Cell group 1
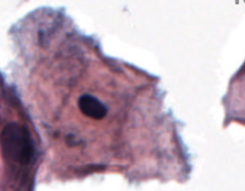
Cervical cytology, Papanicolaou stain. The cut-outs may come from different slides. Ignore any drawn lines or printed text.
Seen here: superficial squamous cell(s) (category: normal cellular component).
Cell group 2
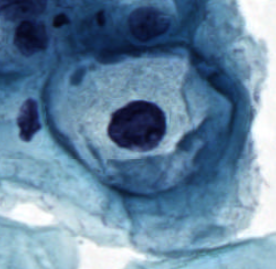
Seen here: low-grade squamous intraepithelial lesion (LSIL) (category: epithelial cell abnormality, squamous).
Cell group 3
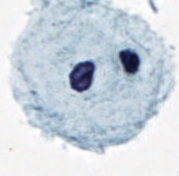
The finding here is superficial squamous cell(s).
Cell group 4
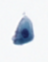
Squamous metaplasia. Category: non-neoplastic finding.
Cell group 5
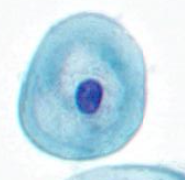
Read as parabasal cell(s).
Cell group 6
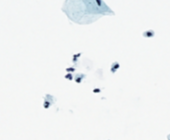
The finding here is neutrophil(s).